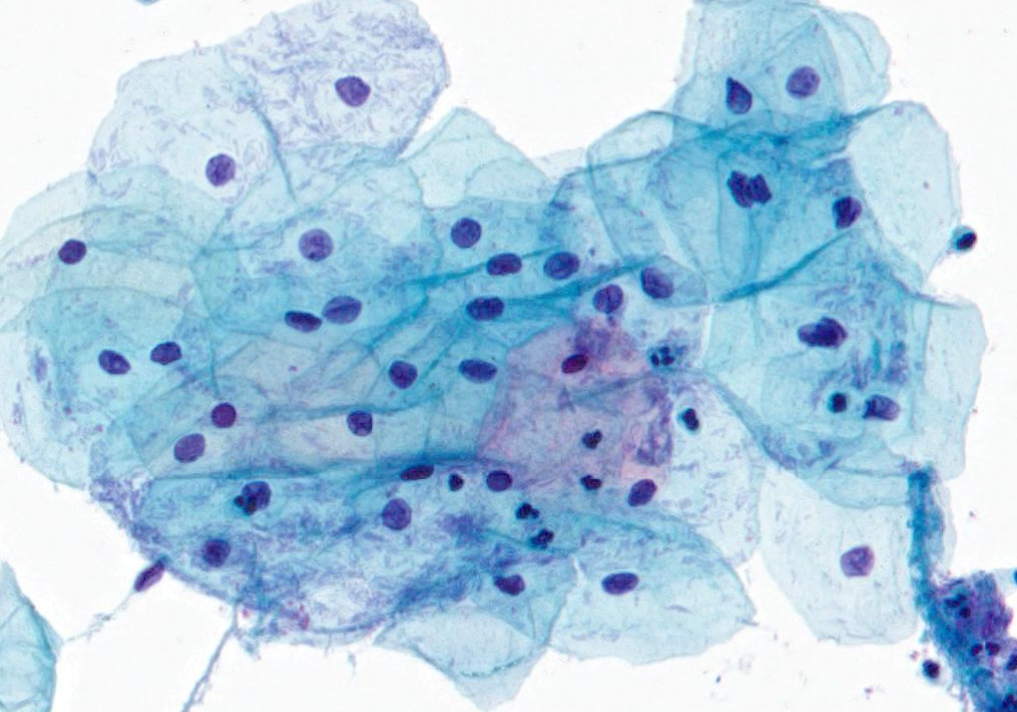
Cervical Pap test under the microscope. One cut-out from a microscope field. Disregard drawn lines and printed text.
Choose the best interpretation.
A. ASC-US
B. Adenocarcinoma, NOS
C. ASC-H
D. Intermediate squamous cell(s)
D. Intermediate squamous cell(s)